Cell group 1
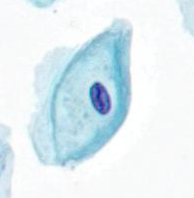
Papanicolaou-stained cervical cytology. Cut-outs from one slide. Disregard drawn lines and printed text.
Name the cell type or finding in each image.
Intermediate squamous cell(s).
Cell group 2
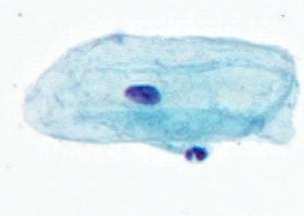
Read as intermediate squamous cell(s).
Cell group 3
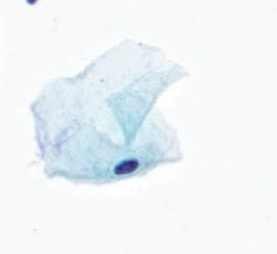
Superficial squamous cell(s).
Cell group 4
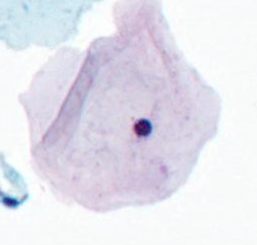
Interpretation: superficial squamous cell(s).
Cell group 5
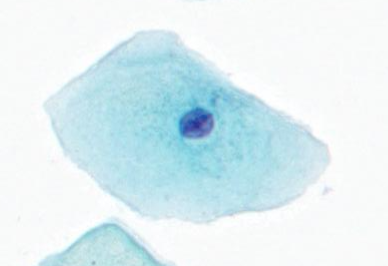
The finding here is intermediate squamous cell(s).
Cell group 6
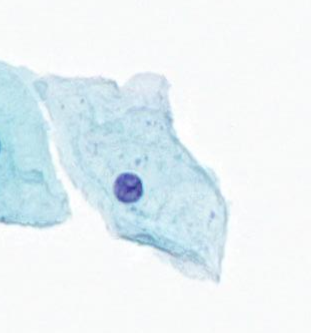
Intermediate squamous cell(s).
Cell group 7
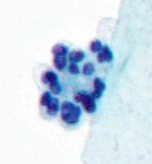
Read as polymorphonuclear neutrophil(s).
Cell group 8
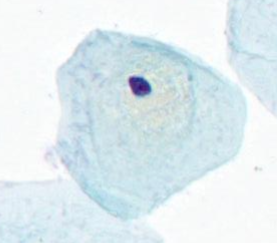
Superficial squamous cell(s).